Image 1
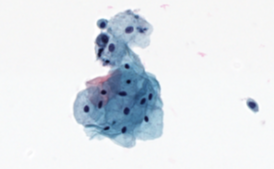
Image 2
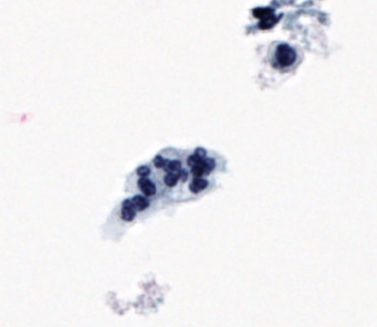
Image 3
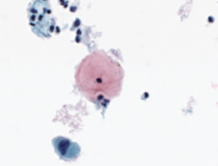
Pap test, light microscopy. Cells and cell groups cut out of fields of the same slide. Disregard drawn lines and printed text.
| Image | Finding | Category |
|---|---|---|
| 1 | intermediate squamous cell(s) | normal cellular component |
| 2 | neutrophil(s) | - |
| 3 | superficial squamous cell(s) | normal cellular component |